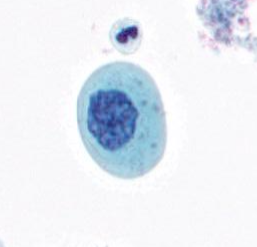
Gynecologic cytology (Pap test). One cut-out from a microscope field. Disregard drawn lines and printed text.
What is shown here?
Read as ASC-H.